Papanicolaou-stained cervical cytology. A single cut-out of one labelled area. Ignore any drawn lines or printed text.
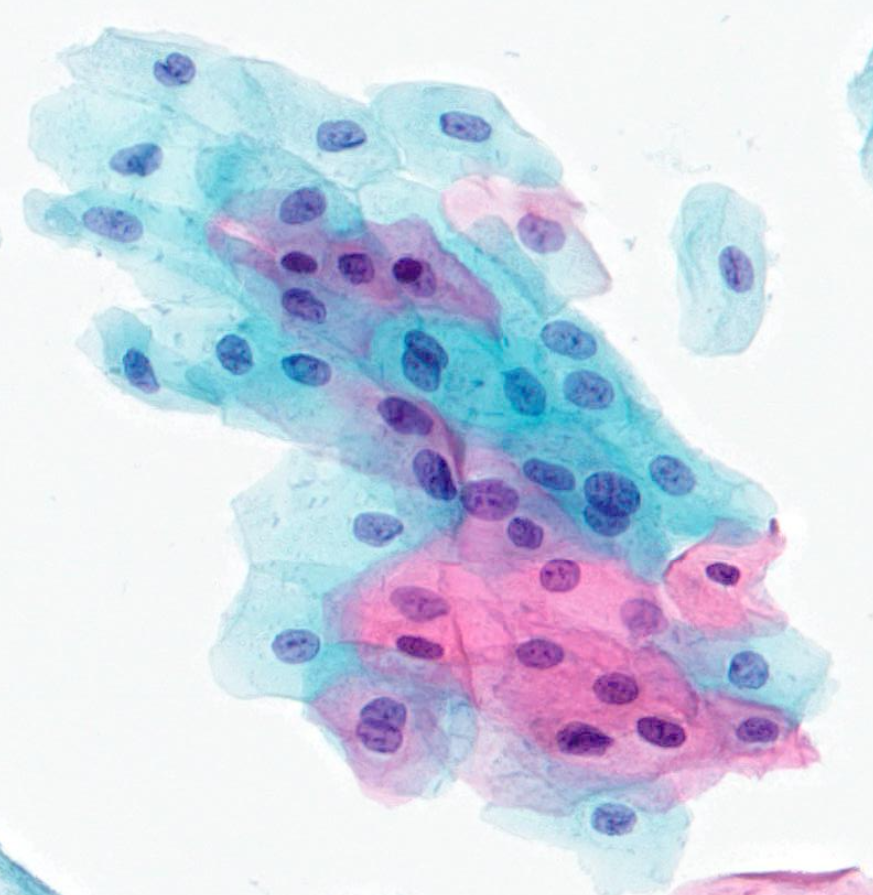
Squamous cell(s) with repair.